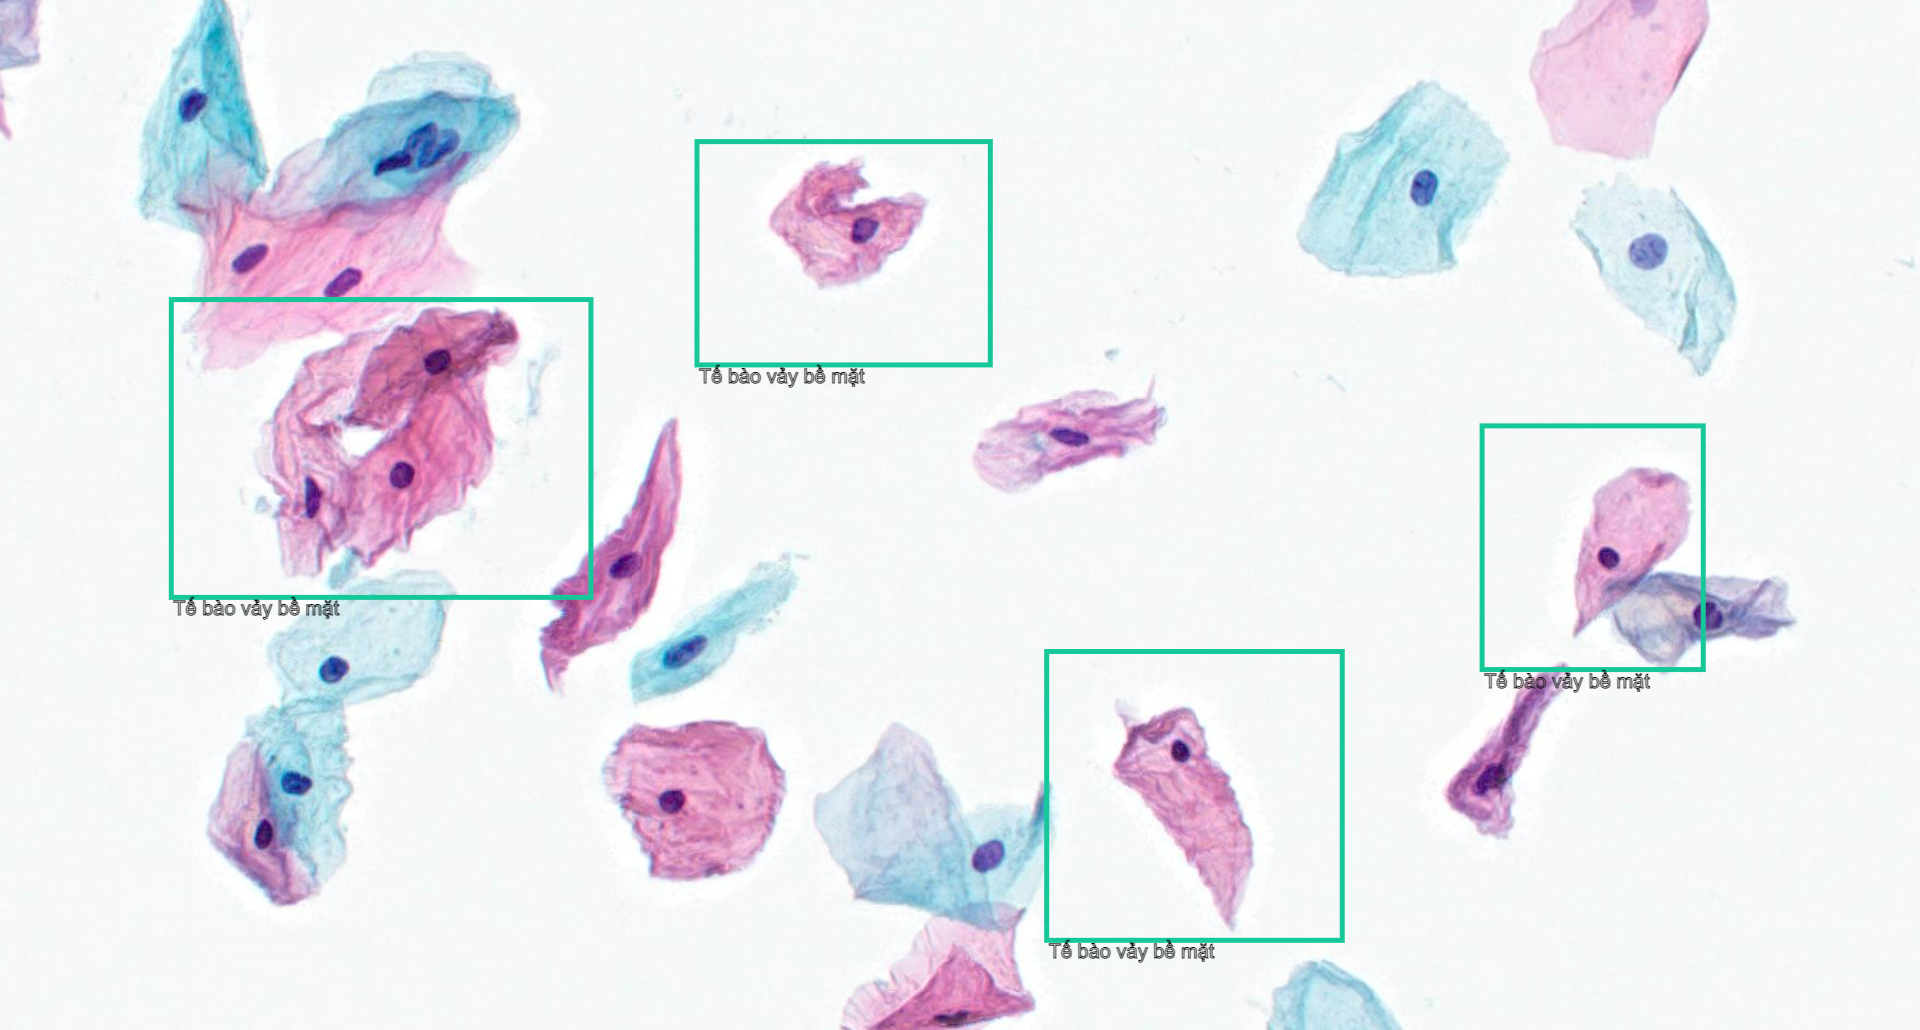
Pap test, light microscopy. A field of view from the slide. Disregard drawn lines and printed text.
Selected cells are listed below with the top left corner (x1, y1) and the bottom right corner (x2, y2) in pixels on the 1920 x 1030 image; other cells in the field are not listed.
- x1=171, y1=300, x2=591, y2=597: superficial squamous cell(s)
- x1=697, y1=142, x2=990, y2=365: superficial squamous cell(s)
- x1=1047, y1=651, x2=1342, y2=940: superficial squamous cell(s)
- x1=1482, y1=426, x2=1703, y2=670: superficial squamous cell(s)